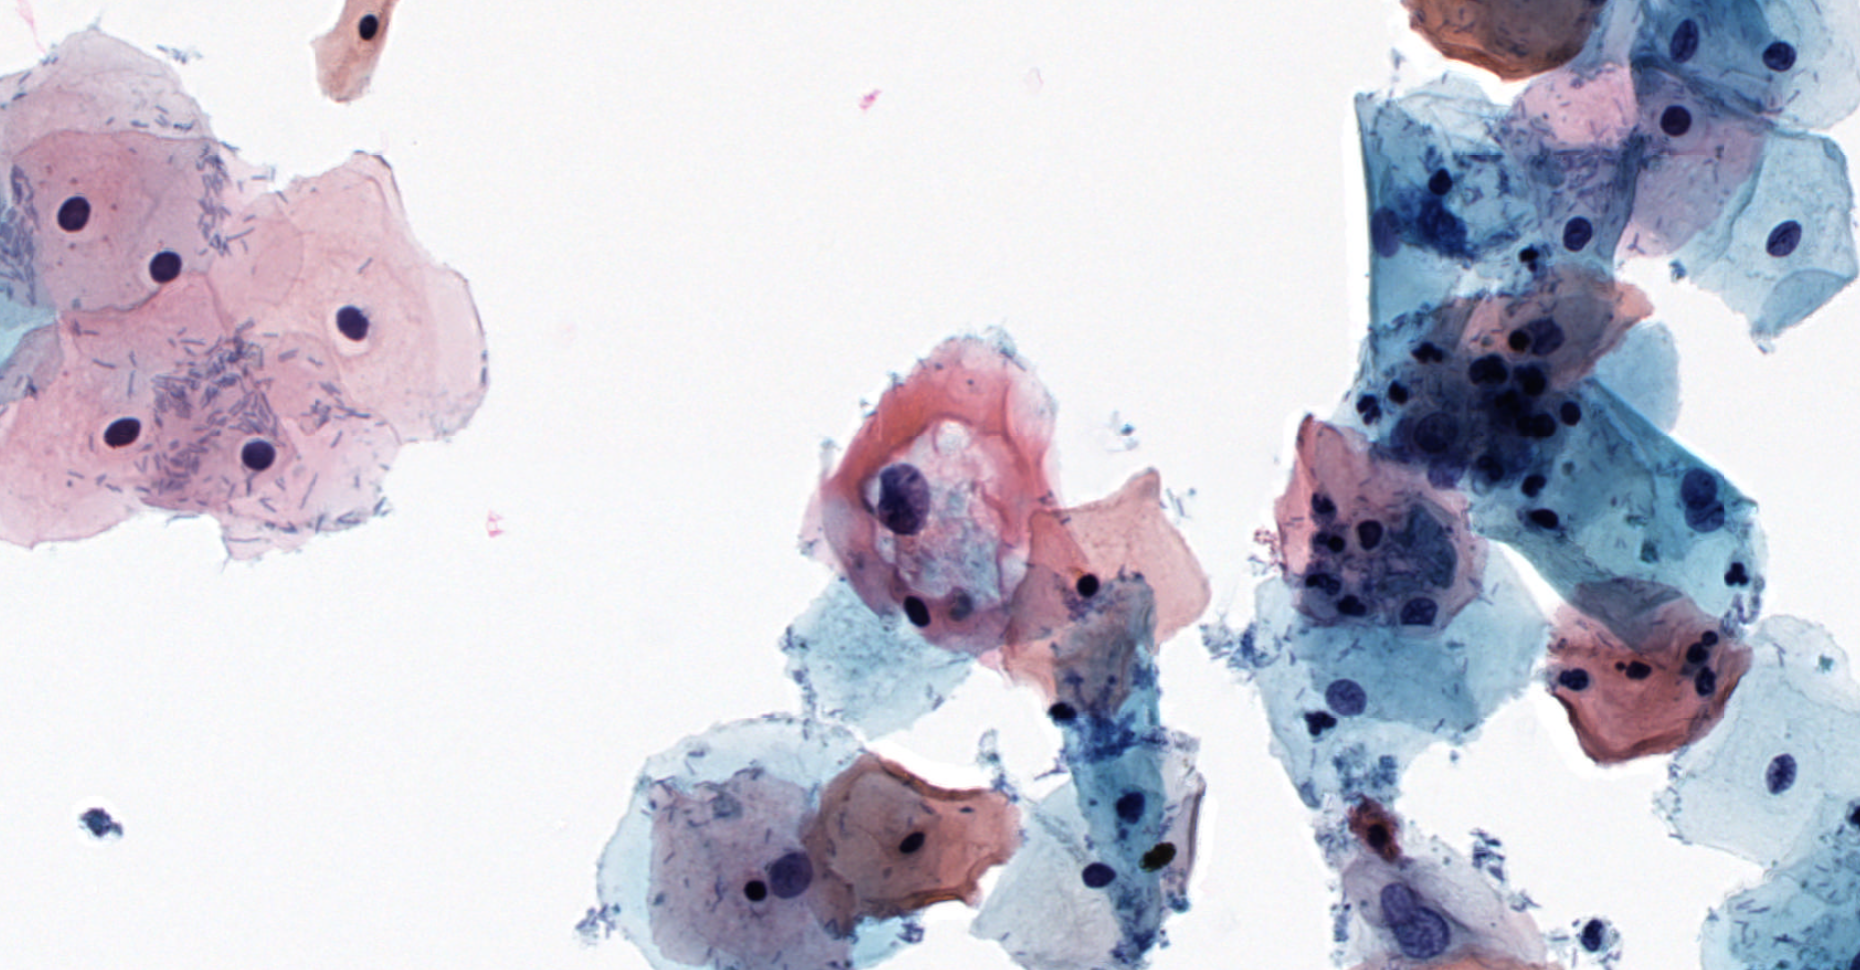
Gynecologic cytology (Pap test).
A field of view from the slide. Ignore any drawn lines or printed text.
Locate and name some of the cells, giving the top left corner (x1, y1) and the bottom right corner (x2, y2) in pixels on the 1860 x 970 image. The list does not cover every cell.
- x1=754, y1=278, x2=1222, y2=700: low-grade squamous intraepithelial lesion (LSIL)